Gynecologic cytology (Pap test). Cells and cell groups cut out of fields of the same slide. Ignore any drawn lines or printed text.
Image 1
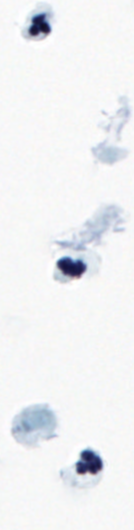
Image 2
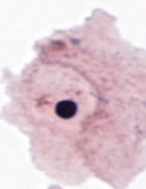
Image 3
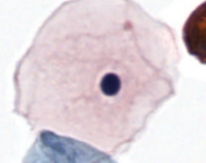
Image 1: neutrophil(s)
Image 2: superficial squamous cell(s)
Image 3: superficial squamous cell(s)